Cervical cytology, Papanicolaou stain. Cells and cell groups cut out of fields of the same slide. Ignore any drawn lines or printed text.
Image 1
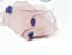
{"finding": "superficial squamous cell(s)", "category": "normal cellular component"}
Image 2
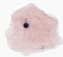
{"finding": "superficial squamous cell(s)", "category": "normal cellular component"}
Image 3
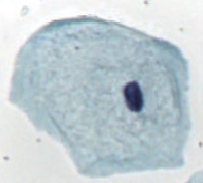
{"finding": "intermediate squamous cell(s)", "category": "normal cellular component"}